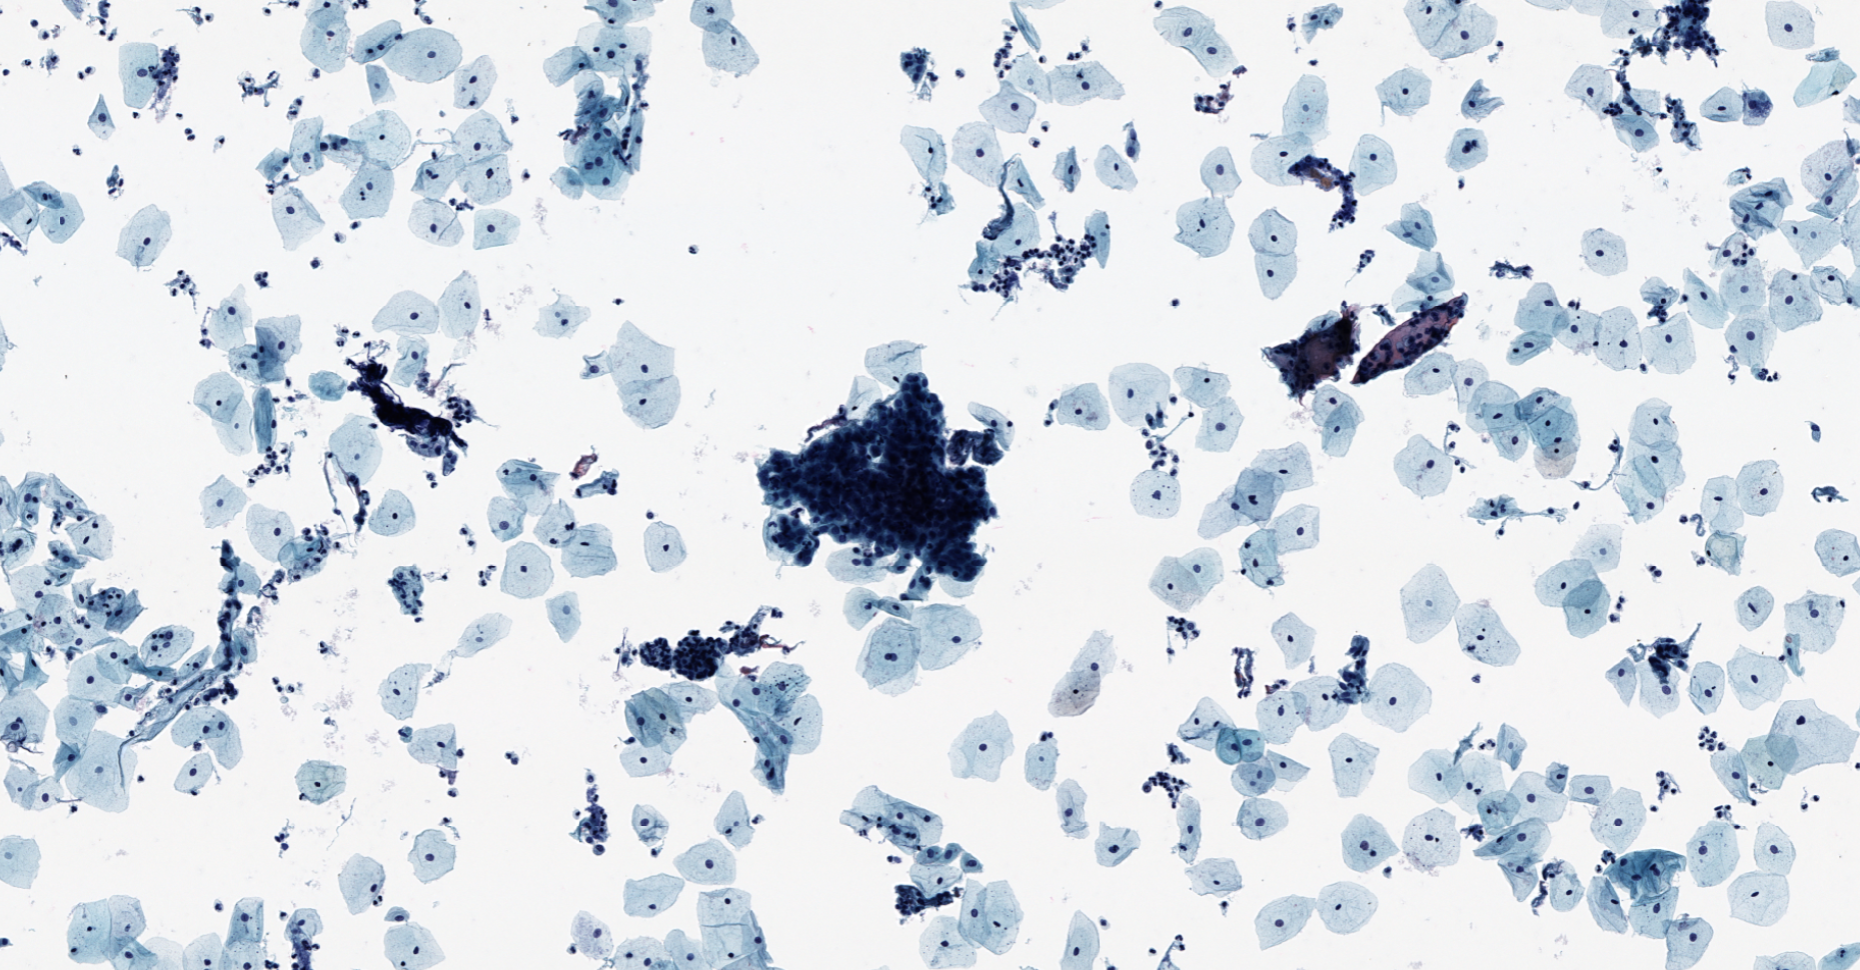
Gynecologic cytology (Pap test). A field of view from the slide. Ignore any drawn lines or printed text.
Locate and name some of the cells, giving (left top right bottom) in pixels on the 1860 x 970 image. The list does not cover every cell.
Neutrophil(s) at (170 109 243 162)
Neutrophil(s) at (256 826 310 864)
Neutrophil(s) at (1151 610 1206 664)
Neutrophil(s) at (1345 246 1394 285)
Neutrophil(s) at (1644 766 1685 817)
Neutrophil(s) at (1694 716 1734 760)